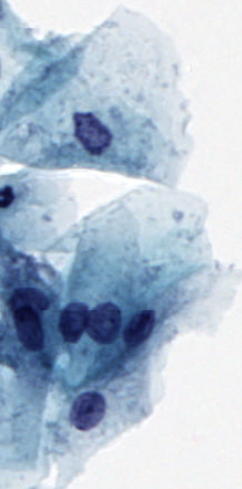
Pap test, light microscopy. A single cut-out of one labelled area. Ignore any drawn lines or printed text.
Finding: intermediate squamous cell(s)
Category: normal cellular component